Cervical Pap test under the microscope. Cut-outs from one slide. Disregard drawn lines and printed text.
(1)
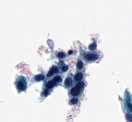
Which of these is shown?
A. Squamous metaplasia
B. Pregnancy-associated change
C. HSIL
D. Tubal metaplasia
C. HSIL
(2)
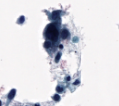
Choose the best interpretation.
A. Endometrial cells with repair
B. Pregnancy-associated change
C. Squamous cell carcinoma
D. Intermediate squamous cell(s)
C. Squamous cell carcinoma
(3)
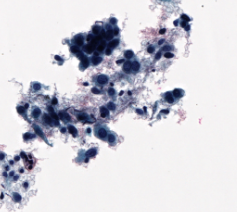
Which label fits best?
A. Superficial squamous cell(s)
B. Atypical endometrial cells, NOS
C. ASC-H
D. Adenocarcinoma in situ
C. ASC-H